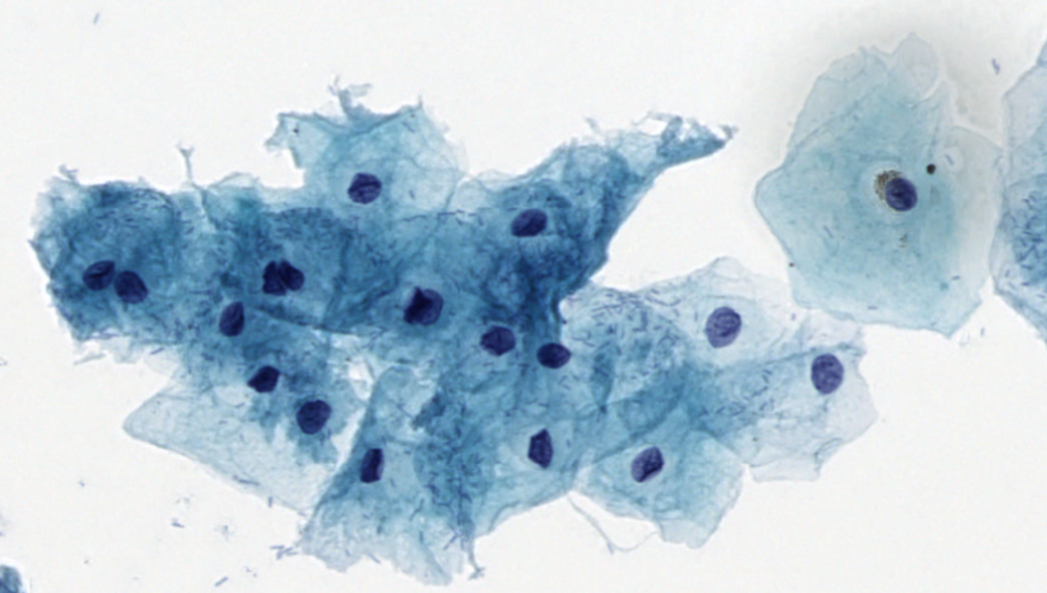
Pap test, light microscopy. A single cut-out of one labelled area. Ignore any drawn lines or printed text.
Finding: intermediate squamous cell(s)
Category: normal cellular component